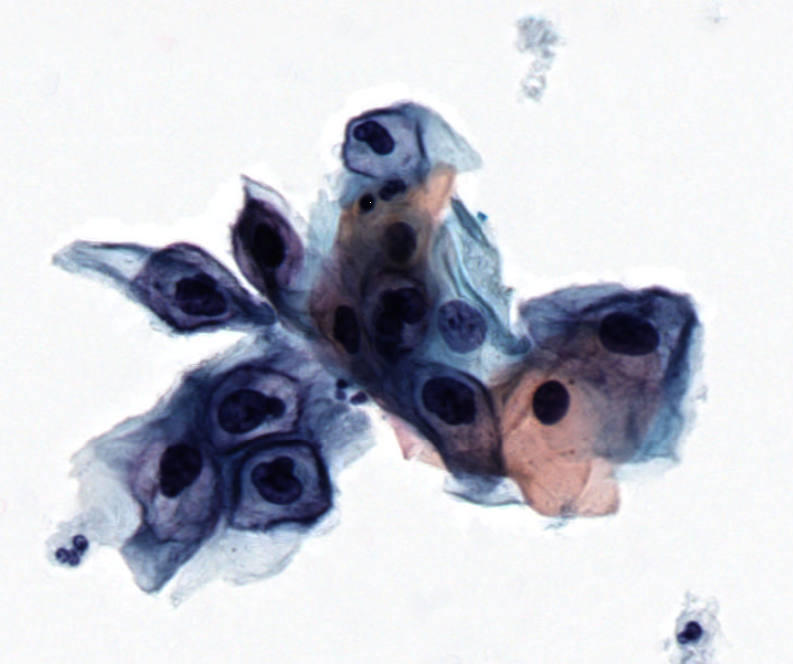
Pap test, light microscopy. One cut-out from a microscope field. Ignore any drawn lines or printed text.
Finding: low-grade squamous intraepithelial lesion (LSIL)
Category: epithelial cell abnormality, squamous